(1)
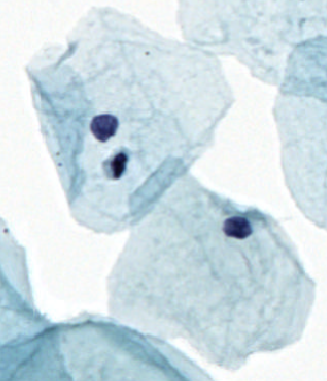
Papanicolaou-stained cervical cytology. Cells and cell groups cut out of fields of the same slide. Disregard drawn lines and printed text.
{"finding": "superficial squamous cell(s)", "category": "normal cellular component"}
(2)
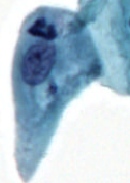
{"finding": "squamous metaplasia", "category": "non-neoplastic finding"}
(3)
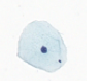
{"finding": "superficial squamous cell(s)", "category": "normal cellular component"}
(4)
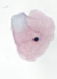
{"finding": "superficial squamous cell(s)", "category": "normal cellular component"}
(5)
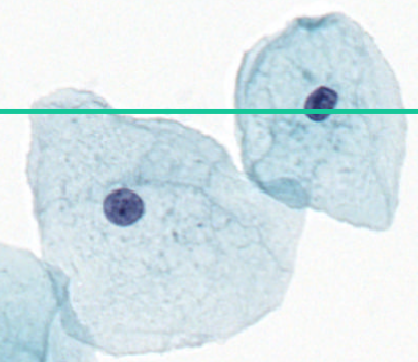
{"finding": "intermediate squamous cell(s)", "category": "normal cellular component"}
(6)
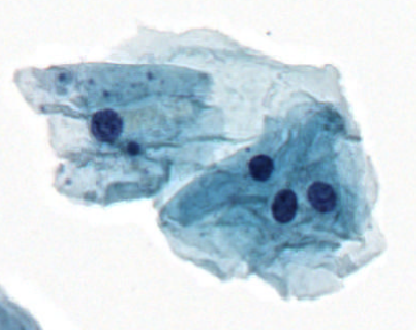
{"finding": "superficial squamous cell(s)", "category": "normal cellular component"}